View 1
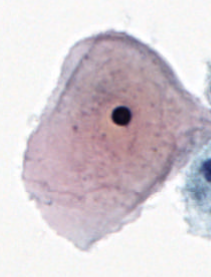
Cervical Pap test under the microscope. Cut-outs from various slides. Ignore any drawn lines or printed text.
Seen here: superficial squamous cell(s) (category: normal cellular component).
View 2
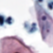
Read as Trichomonas vaginalis.
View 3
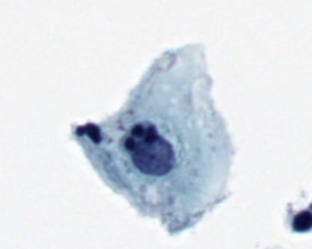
Intermediate squamous cell(s).